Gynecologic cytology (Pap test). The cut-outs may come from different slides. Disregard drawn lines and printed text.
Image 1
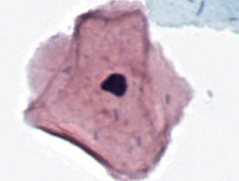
Interpretation: superficial squamous cell(s).
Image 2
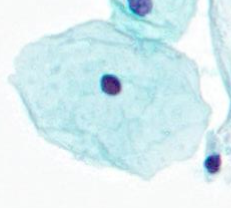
This shows superficial squamous cell(s).
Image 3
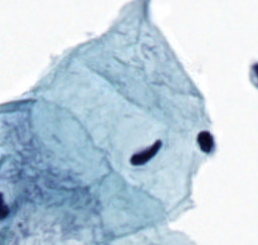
Read as intermediate squamous cell(s).